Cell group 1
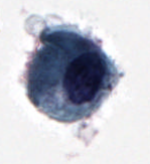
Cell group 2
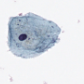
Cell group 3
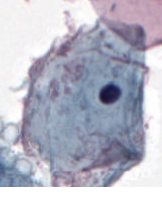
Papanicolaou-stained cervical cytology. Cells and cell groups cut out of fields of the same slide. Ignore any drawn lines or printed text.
{"cell_group_1": "parabasal cell(s)", "cell_group_2": "intermediate squamous cell(s)", "cell_group_3": "intermediate squamous cell(s)"}